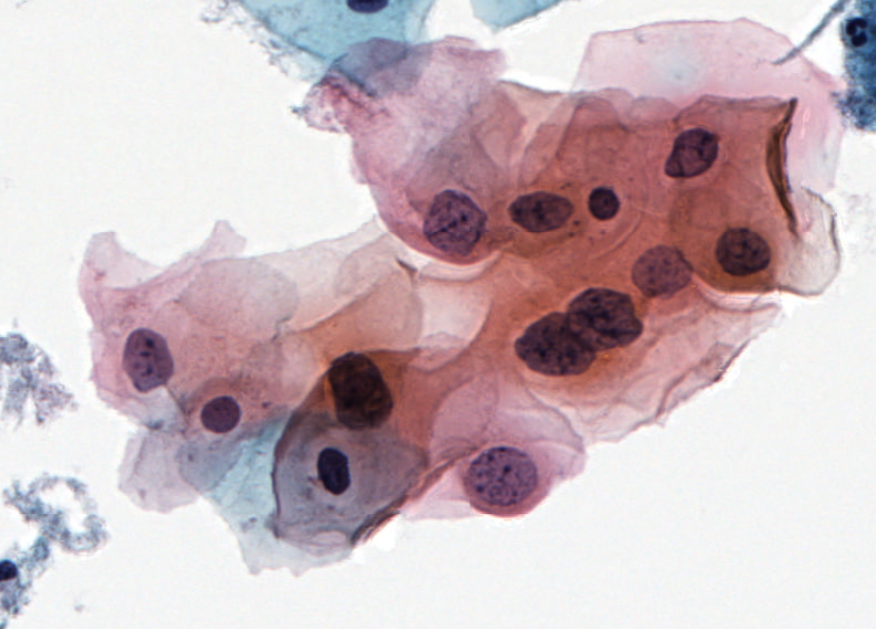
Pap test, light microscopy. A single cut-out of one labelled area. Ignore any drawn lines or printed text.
{"finding": "LSIL", "category": "epithelial cell abnormality, squamous"}